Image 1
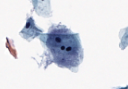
Papanicolaou-stained cervical cytology.
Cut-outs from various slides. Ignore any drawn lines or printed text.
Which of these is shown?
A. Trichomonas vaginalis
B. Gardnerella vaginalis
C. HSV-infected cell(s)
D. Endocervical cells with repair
B. Gardnerella vaginalis
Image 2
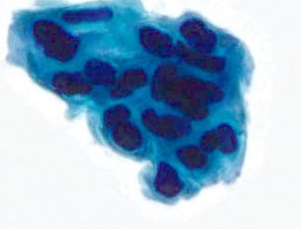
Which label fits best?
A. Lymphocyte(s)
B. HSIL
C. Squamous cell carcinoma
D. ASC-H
B. HSIL